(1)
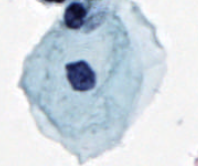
Cervical Pap test under the microscope.
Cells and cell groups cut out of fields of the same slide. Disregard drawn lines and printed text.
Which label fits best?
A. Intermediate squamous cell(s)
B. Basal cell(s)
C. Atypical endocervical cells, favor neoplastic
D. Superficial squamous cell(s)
A. Intermediate squamous cell(s)
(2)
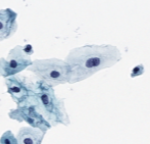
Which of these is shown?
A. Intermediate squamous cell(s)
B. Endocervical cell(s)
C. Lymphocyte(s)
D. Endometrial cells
A. Intermediate squamous cell(s)